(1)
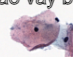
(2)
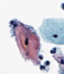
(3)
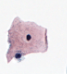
Pap test, light microscopy.
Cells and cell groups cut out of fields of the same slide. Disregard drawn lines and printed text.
Image 1: superficial squamous cell(s)
Image 2: superficial squamous cell(s)
Image 3: superficial squamous cell(s)